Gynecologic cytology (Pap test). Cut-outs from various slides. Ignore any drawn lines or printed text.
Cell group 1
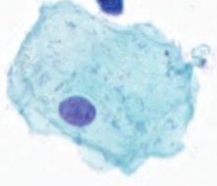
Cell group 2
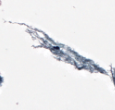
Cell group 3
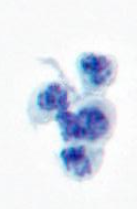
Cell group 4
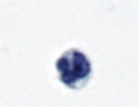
Cell group 1: intermediate squamous cell(s)
Cell group 2: Candida spp.
Cell group 3: neutrophil(s)
Cell group 4: neutrophil(s)